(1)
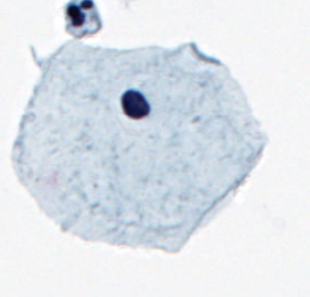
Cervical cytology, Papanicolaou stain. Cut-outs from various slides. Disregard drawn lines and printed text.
This shows superficial squamous cell(s).
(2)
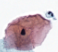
Superficial squamous cell(s). Category: normal cellular component.
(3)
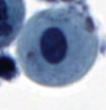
Seen here: parabasal cell(s) (category: normal cellular component).
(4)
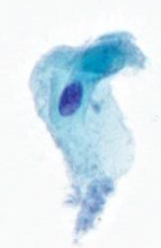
Intermediate squamous cell(s). Category: normal cellular component.
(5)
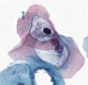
Interpretation: LSIL.
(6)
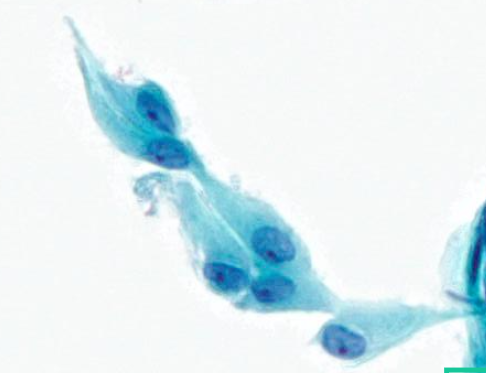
Interpretation: squamous metaplasia.
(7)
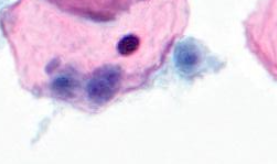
Interpretation: Trichomonas vaginalis.
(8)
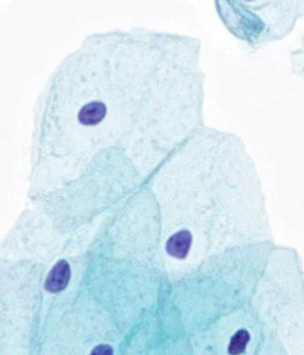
The finding here is intermediate squamous cell(s).